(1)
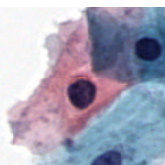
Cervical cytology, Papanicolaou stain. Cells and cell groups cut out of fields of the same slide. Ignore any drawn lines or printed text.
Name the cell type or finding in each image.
The finding here is ASC-US.
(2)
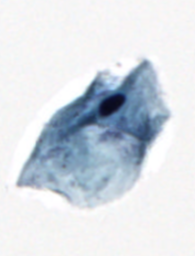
Superficial squamous cell(s).
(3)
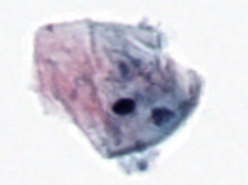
The finding here is superficial squamous cell(s).